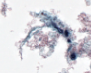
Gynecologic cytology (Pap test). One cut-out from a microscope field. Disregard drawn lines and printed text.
This shows Candida spp.